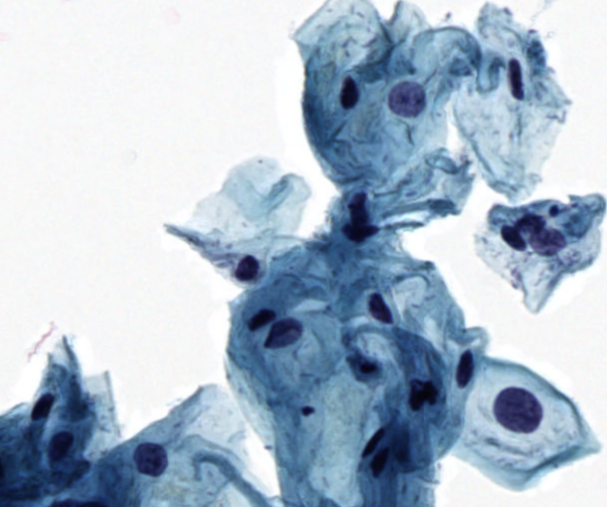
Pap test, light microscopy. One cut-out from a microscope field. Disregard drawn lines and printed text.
Finding: atypical squamous cells of undetermined significance (ASC-US)
Category: epithelial cell abnormality, squamous